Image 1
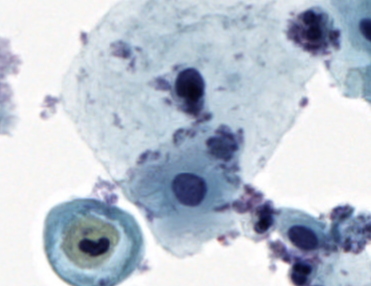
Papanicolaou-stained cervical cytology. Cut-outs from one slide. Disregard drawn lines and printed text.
Parabasal cell(s). Category: normal cellular component.
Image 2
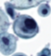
Atypical squamous cells, cannot exclude HSIL (ASC-H).